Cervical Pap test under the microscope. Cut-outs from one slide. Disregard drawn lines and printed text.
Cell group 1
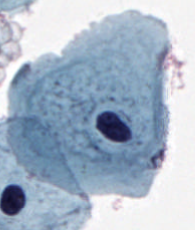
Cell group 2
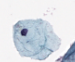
Cell group 1: intermediate squamous cell(s)
Cell group 2: intermediate squamous cell(s)